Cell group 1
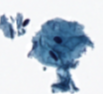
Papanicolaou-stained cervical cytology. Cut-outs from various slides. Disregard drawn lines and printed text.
The finding here is superficial squamous cell(s).
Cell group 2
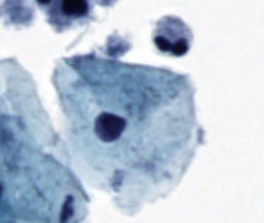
Interpretation: intermediate squamous cell(s).
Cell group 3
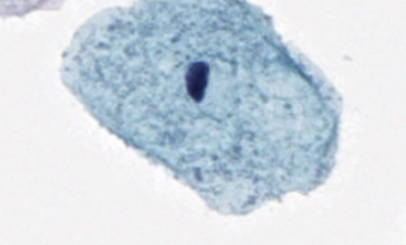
Read as intermediate squamous cell(s).